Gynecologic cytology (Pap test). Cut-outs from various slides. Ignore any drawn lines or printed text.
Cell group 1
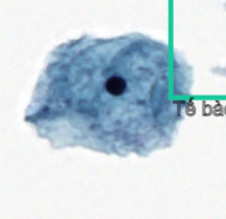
{"finding": "intermediate squamous cell(s)", "category": "normal cellular component"}
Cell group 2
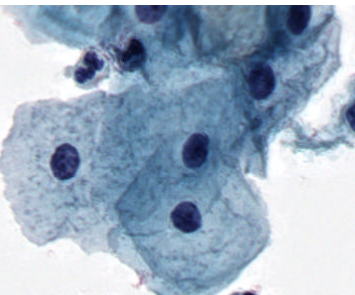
{"finding": "intermediate squamous cell(s)", "category": "normal cellular component"}
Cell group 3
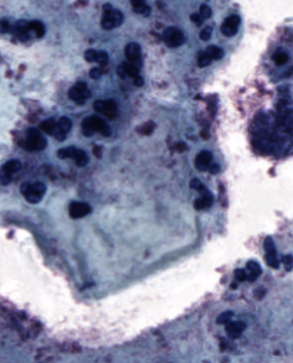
{"finding": "Gardnerella vaginalis", "category": "organism"}
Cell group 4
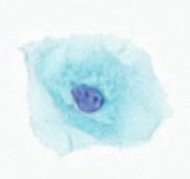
{"finding": "intermediate squamous cell(s)", "category": "normal cellular component"}
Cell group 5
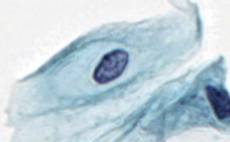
{"finding": "intermediate squamous cell(s)", "category": "normal cellular component"}
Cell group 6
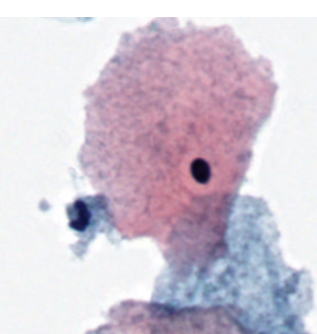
{"finding": "Gardnerella vaginalis", "category": "organism"}
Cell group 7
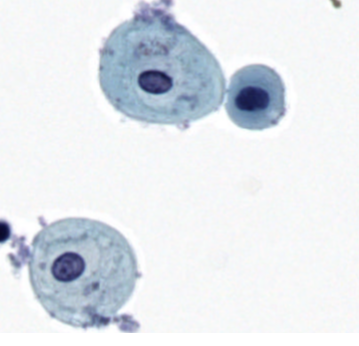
{"finding": "parabasal cell(s)", "category": "normal cellular component"}
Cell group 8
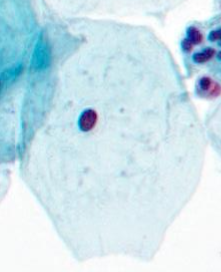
{"finding": "superficial squamous cell(s)", "category": "normal cellular component"}